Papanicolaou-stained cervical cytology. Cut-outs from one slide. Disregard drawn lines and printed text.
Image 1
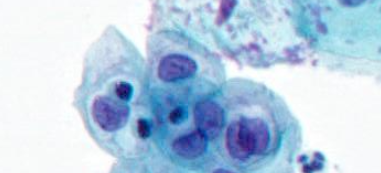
Finding: HSIL
Category: epithelial cell abnormality, squamous
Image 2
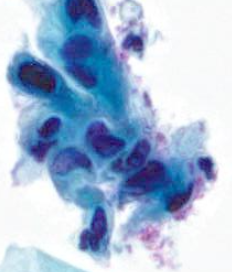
Finding: ASC-H
Category: epithelial cell abnormality, squamous
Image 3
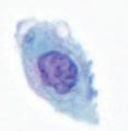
Finding: squamous metaplasia
Category: non-neoplastic finding
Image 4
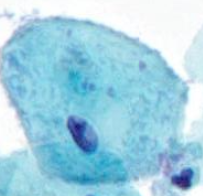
Finding: Gardnerella vaginalis
Category: organism
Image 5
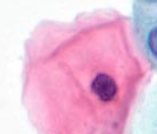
Finding: superficial squamous cell(s)
Category: normal cellular component